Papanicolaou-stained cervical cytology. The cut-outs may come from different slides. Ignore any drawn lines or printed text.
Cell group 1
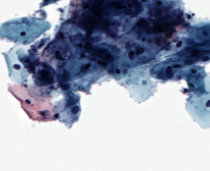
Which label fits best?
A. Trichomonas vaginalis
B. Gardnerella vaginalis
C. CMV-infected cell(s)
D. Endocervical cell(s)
B. Gardnerella vaginalis
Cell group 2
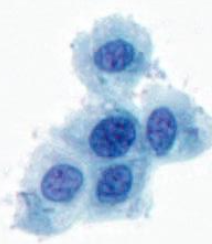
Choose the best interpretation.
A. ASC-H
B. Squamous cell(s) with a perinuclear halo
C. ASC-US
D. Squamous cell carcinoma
A. ASC-H
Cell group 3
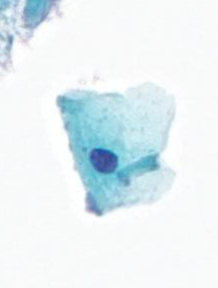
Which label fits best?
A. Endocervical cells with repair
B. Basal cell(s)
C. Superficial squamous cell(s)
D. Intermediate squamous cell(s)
D. Intermediate squamous cell(s)